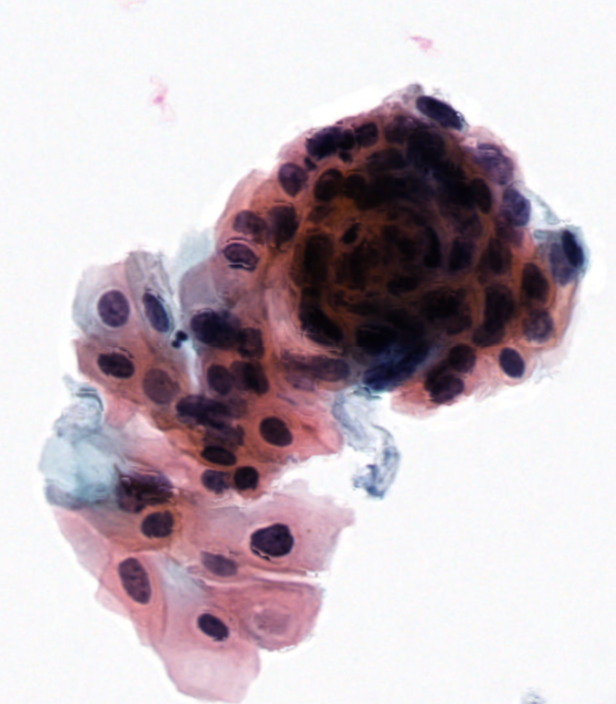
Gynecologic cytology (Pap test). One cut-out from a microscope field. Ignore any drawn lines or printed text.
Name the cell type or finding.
The finding here is LSIL.